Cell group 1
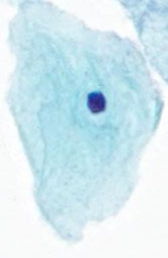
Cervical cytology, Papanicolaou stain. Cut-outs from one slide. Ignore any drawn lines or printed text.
Read as superficial squamous cell(s).
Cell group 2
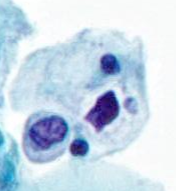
Interpretation: high-grade squamous intraepithelial lesion (HSIL).